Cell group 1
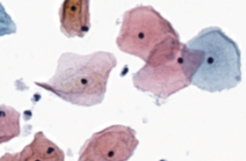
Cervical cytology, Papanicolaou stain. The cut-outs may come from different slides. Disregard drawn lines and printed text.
Superficial squamous cell(s).
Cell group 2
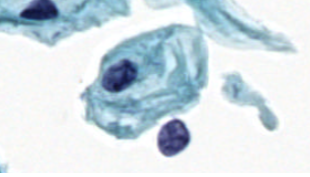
Atypical squamous cells of undetermined significance (ASC-US).
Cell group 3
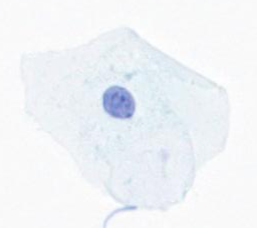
Read as intermediate squamous cell(s).
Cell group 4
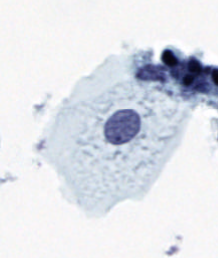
Intermediate squamous cell(s).
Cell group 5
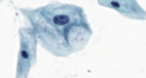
Squamous cell(s) with repair. Category: non-neoplastic finding.
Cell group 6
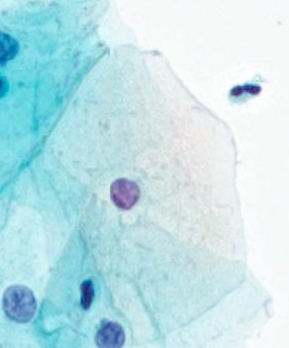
Atypical squamous cells of undetermined significance (ASC-US).